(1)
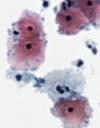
Pap test, light microscopy.
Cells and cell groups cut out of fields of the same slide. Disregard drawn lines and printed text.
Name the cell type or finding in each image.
Seen here: shift in flora suggestive of bacterial vaginosis (category: organism).
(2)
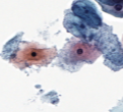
Shift in flora suggestive of bacterial vaginosis. Category: organism.
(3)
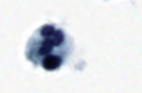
Polymorphonuclear neutrophil(s).
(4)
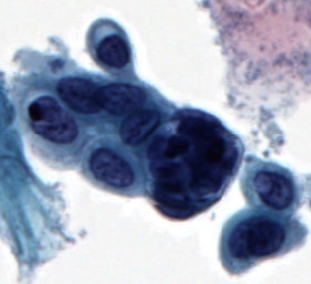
This shows parabasal cell(s).